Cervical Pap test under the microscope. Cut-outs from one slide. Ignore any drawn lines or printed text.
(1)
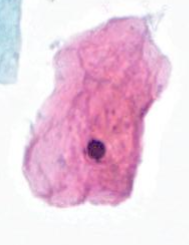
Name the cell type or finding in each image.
Interpretation: superficial squamous cell(s).
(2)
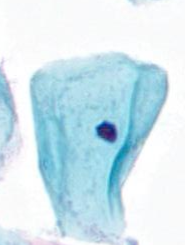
This shows superficial squamous cell(s).
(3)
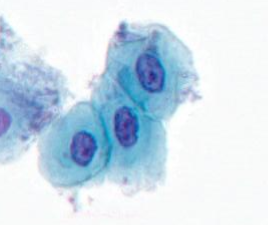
Seen here: ASC-H (category: epithelial cell abnormality, squamous).
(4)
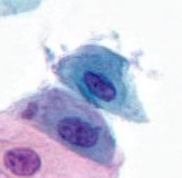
The finding here is low-grade squamous intraepithelial lesion (LSIL).
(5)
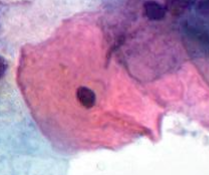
Interpretation: superficial squamous cell(s).